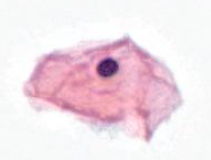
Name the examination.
Cervical cytology, Papanicolaou stain.
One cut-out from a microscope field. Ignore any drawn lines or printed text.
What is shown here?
This shows superficial squamous cell(s).